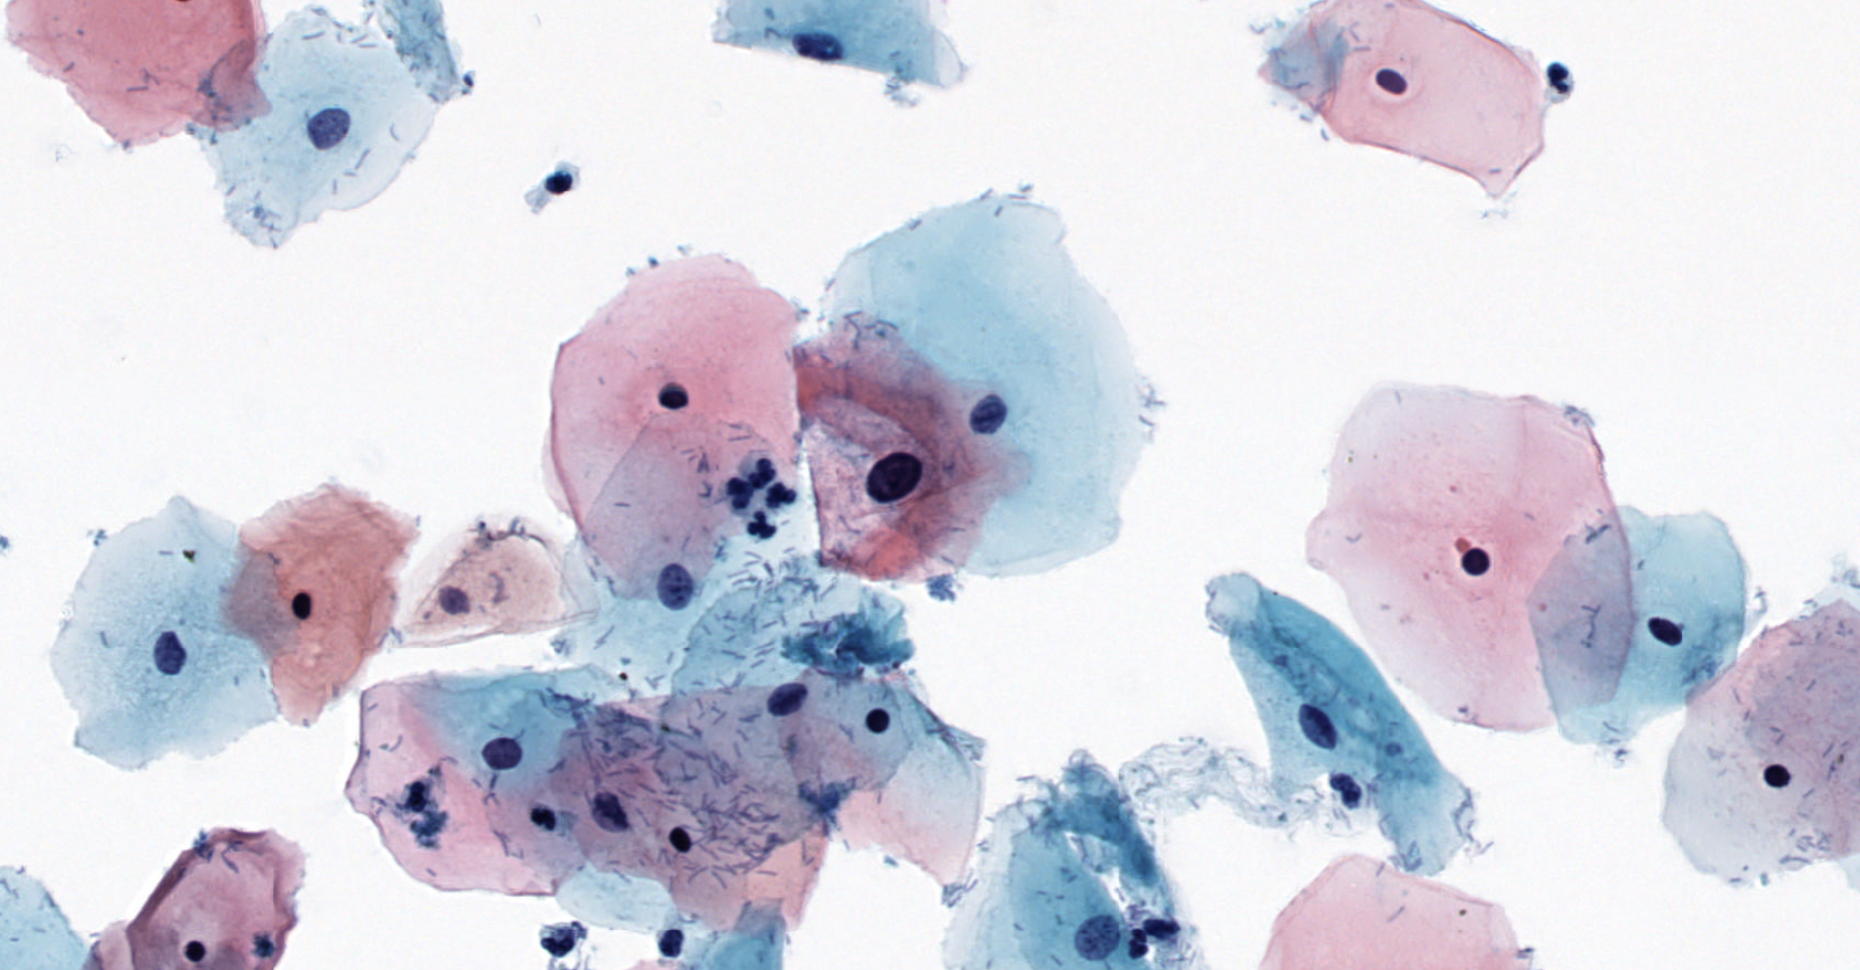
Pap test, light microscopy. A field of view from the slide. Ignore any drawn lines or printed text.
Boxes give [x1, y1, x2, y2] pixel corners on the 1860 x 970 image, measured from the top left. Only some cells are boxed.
- [669, 289, 1064, 652]: LSIL